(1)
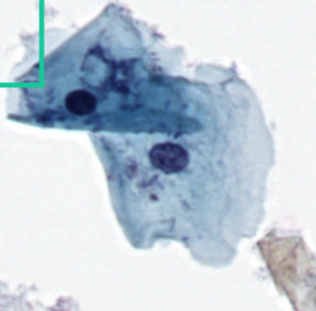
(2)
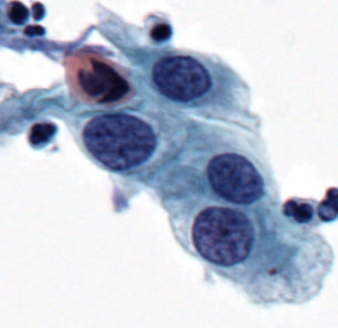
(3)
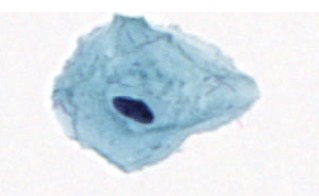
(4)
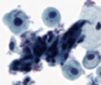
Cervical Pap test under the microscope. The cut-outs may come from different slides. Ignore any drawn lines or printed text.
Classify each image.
Image 1: intermediate squamous cell(s)
Image 2: HSIL
Image 3: intermediate squamous cell(s)
Image 4: ASC-H